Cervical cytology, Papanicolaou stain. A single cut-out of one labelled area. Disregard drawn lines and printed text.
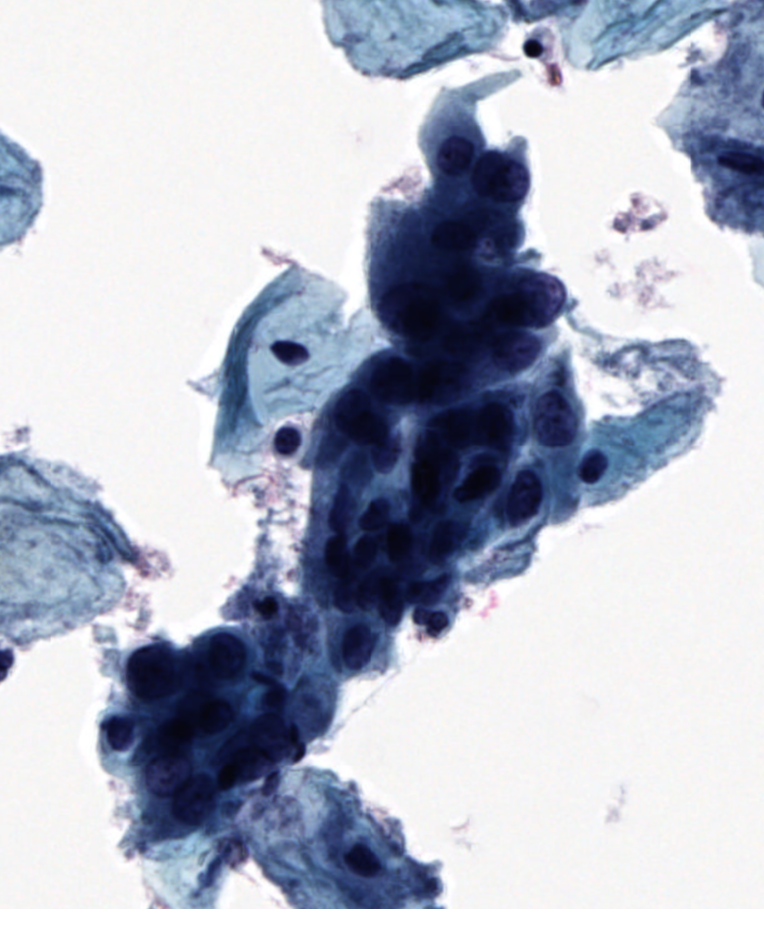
{"finding": "HSIL", "category": "epithelial cell abnormality, squamous"}